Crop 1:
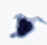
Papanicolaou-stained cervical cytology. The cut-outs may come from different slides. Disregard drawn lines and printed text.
{"finding": "ASC-H", "category": "epithelial cell abnormality, squamous"}
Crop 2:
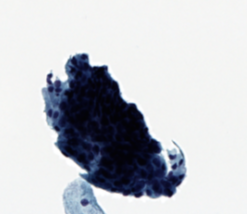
{"finding": "endocervical cell(s)", "category": "normal cellular component"}